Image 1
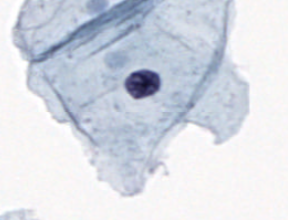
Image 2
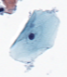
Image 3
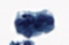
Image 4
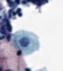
Cervical Pap test under the microscope.
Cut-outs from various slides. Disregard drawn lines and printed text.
Image 1: intermediate squamous cell(s)
Image 2: intermediate squamous cell(s)
Image 3: endocervical glandular cell(s)
Image 4: squamous metaplasia